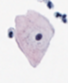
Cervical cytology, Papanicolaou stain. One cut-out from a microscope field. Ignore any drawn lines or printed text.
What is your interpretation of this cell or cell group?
Read as superficial squamous cell(s).